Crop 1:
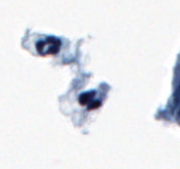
Cervical Pap test under the microscope.
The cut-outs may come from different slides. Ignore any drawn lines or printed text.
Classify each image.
Interpretation: polymorphonuclear neutrophil(s).
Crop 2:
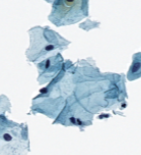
Intermediate squamous cell(s).
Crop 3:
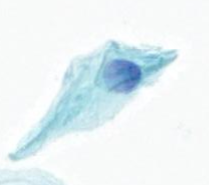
Seen here: squamous metaplasia (category: non-neoplastic finding).
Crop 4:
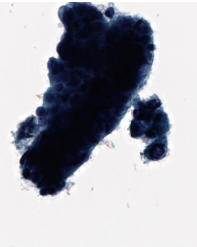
Atypical glandular cells, favor neoplastic. Category: epithelial cell abnormality, glandular.
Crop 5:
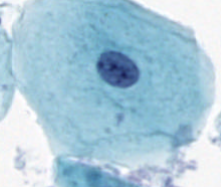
Interpretation: intermediate squamous cell(s).
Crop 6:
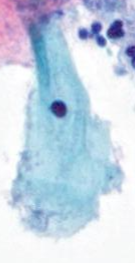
This shows superficial squamous cell(s).
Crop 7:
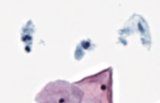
Trichomonas vaginalis.
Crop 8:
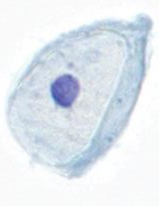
Intermediate squamous cell(s). Category: normal cellular component.